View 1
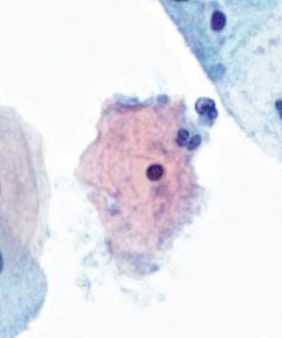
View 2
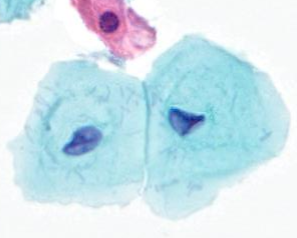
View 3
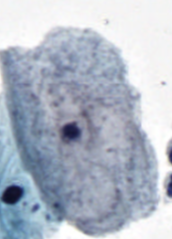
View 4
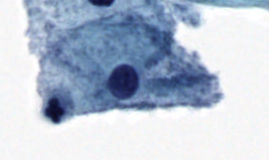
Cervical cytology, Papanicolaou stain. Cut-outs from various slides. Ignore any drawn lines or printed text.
View 1: superficial squamous cell(s)
View 2: intermediate squamous cell(s)
View 3: superficial squamous cell(s)
View 4: intermediate squamous cell(s)